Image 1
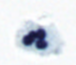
Papanicolaou-stained cervical cytology.
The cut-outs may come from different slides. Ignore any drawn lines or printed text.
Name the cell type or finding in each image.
This shows polymorphonuclear neutrophil(s).
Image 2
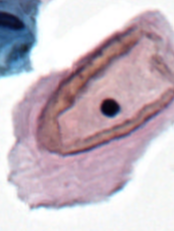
The finding here is superficial squamous cell(s).
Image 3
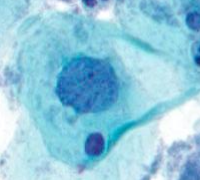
The finding here is ASC-US.
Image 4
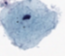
The finding here is superficial squamous cell(s).
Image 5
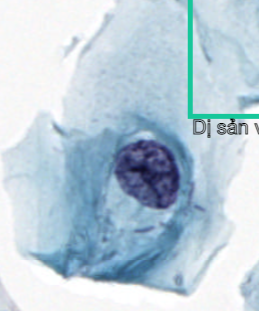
Interpretation: ASC-US.